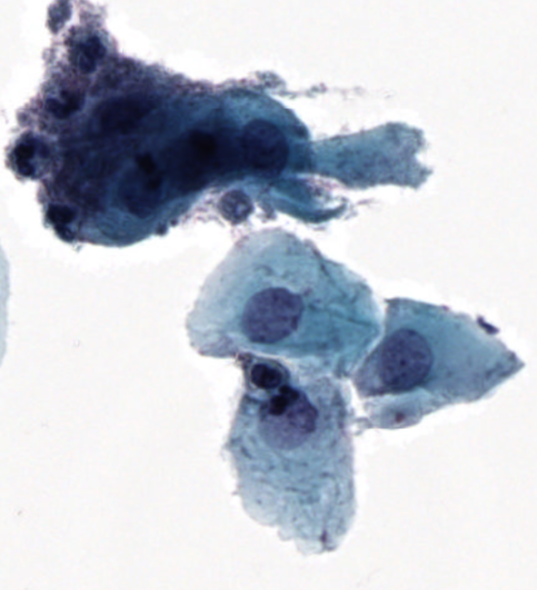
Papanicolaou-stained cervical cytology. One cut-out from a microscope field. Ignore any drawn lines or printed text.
Seen here: squamous metaplasia (category: non-neoplastic finding).